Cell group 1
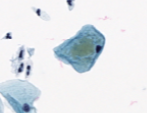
Papanicolaou-stained cervical cytology.
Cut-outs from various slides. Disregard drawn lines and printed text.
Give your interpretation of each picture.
Read as pregnancy-associated change.
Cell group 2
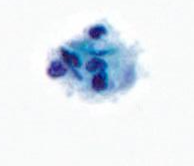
The finding here is polymorphonuclear neutrophil(s).